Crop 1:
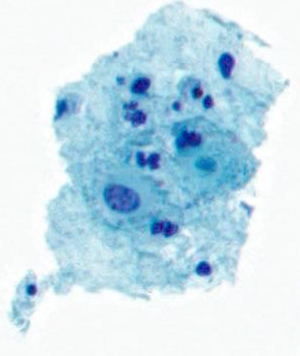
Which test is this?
Pap test, light microscopy.
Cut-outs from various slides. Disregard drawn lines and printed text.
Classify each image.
Seen here: intermediate squamous cell(s) (category: normal cellular component).
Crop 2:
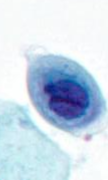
Seen here: atypical squamous cells, cannot exclude HSIL (ASC-H) (category: epithelial cell abnormality, squamous).
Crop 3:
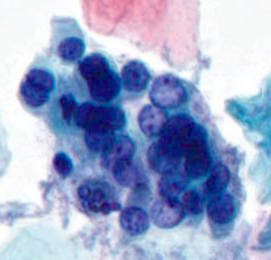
Endocervical glandular cell(s). Category: normal cellular component.
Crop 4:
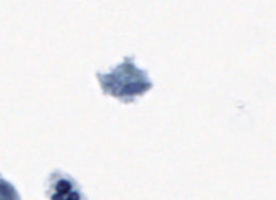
The finding here is Trichomonas vaginalis.
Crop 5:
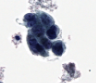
Interpretation: HSIL.